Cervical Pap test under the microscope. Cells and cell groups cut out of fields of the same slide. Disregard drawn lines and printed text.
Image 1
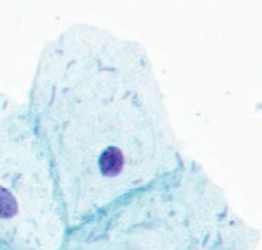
The finding here is superficial squamous cell(s).
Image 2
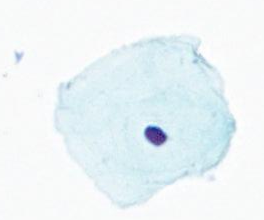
This shows superficial squamous cell(s).
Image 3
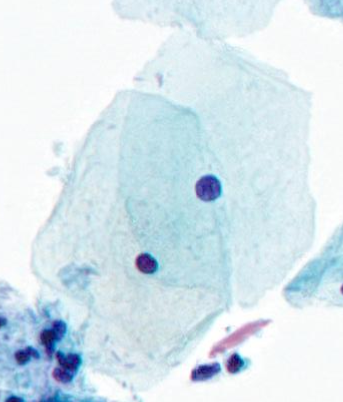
The finding here is superficial squamous cell(s).
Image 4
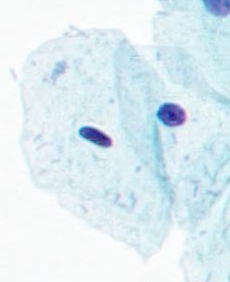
The finding here is atypical squamous cells of undetermined significance (ASC-US).